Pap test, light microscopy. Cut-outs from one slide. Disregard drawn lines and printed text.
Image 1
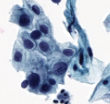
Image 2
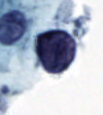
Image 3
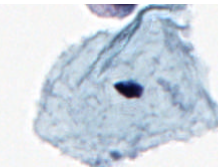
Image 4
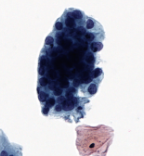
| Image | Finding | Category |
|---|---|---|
| 1 | low-grade squamous intraepithelial lesion (LSIL) | epithelial cell abnormality, squamous |
| 2 | ASC-H | epithelial cell abnormality, squamous |
| 3 | superficial squamous cell(s) | normal cellular component |
| 4 | high-grade squamous intraepithelial lesion (HSIL) | epithelial cell abnormality, squamous |